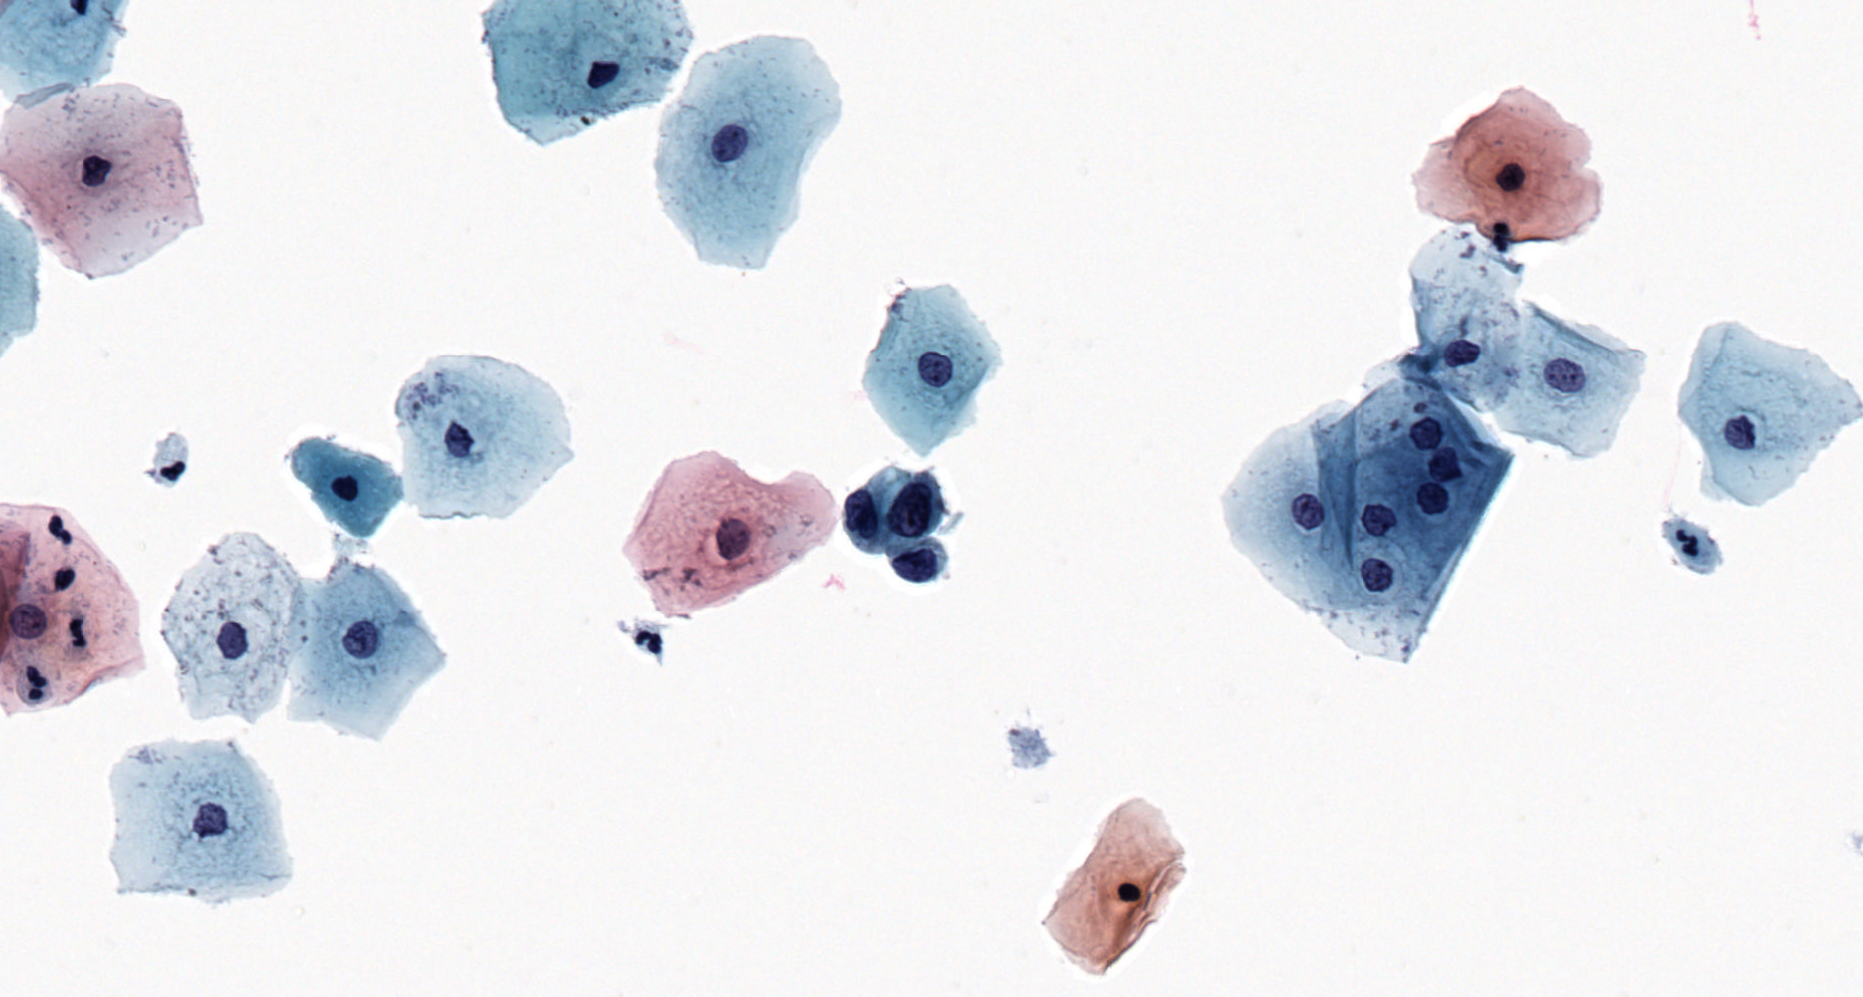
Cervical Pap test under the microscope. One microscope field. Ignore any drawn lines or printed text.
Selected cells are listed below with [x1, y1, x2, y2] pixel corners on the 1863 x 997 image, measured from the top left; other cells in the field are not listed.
Superficial squamous cell(s) at [2, 79, 238, 304]
HSIL at [810, 427, 1004, 626]
Superficial squamous cell(s) at [986, 769, 1239, 991]
ASC-US at [1373, 48, 1669, 268]